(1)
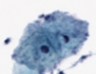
Cervical cytology, Papanicolaou stain.
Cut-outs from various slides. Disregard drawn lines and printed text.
The finding here is Gardnerella vaginalis.
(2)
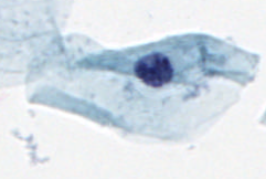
Read as intermediate squamous cell(s).
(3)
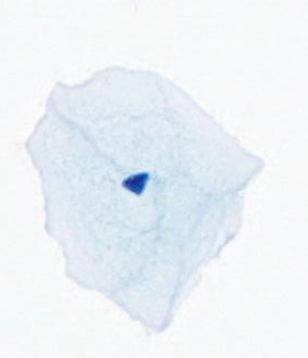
The finding here is superficial squamous cell(s).
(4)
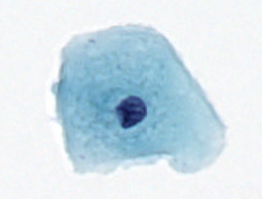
Intermediate squamous cell(s). Category: normal cellular component.
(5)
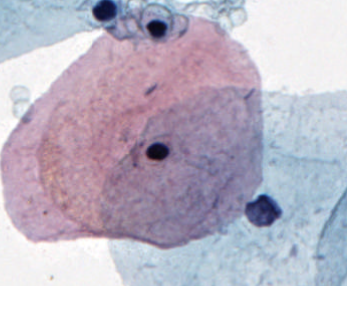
The finding here is superficial squamous cell(s).
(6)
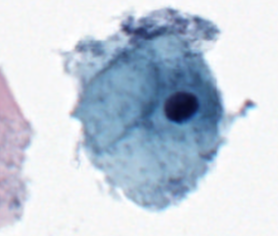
The finding here is intermediate squamous cell(s).
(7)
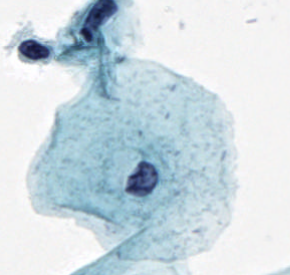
Intermediate squamous cell(s).
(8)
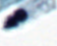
Polymorphonuclear neutrophil(s).